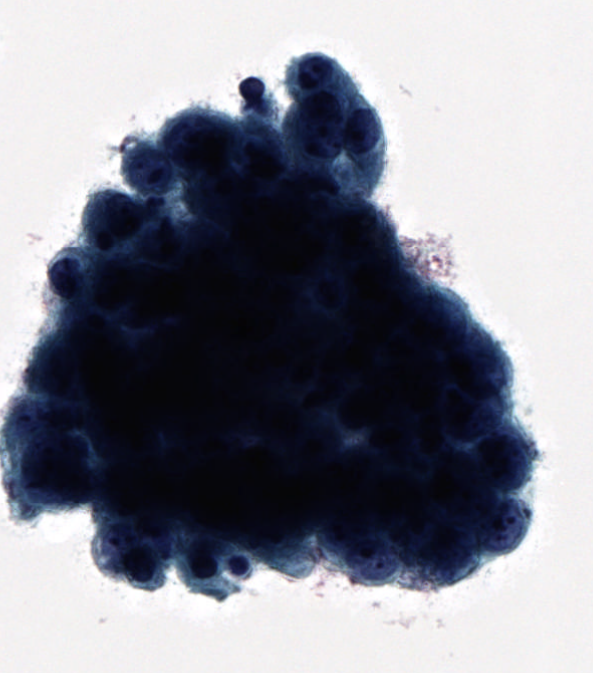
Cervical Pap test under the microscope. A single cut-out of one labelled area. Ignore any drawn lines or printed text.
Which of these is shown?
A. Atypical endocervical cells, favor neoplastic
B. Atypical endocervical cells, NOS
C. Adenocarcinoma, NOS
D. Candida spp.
C. Adenocarcinoma, NOS